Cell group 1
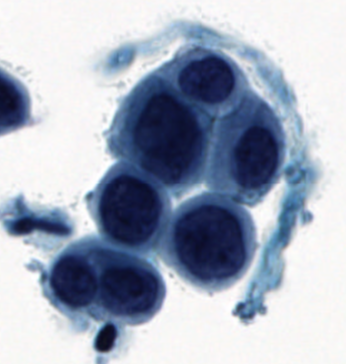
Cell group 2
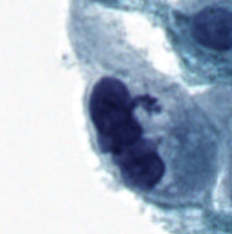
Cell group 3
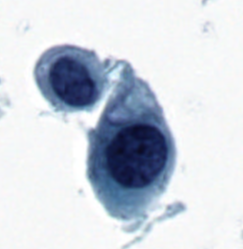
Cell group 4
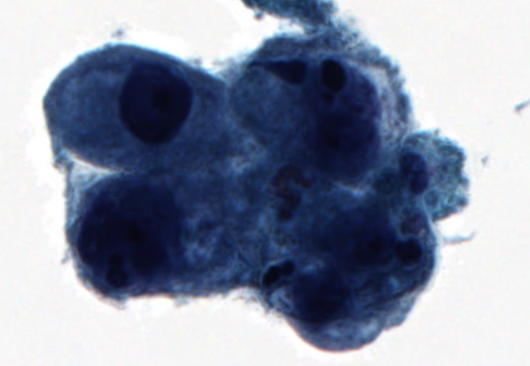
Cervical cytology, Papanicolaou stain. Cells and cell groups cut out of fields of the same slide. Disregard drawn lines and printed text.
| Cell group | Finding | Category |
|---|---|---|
| 1 | high-grade squamous intraepithelial lesion (HSIL) | epithelial cell abnormality, squamous |
| 2 | atypical glandular cells, favor neoplastic (AGC-FN) | epithelial cell abnormality, glandular |
| 3 | ASC-US | epithelial cell abnormality, squamous |
| 4 | atypical endocervical cells, NOS | epithelial cell abnormality, glandular |